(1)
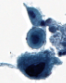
Papanicolaou-stained cervical cytology.
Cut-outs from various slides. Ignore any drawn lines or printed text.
Interpretation: high-grade squamous intraepithelial lesion (HSIL).
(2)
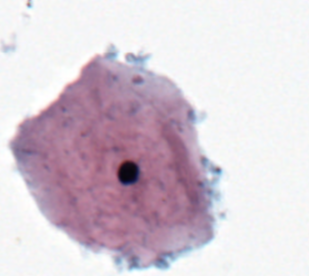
This shows superficial squamous cell(s).
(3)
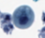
Read as parabasal cell(s).
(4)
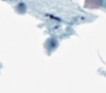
Interpretation: Trichomonas vaginalis.